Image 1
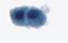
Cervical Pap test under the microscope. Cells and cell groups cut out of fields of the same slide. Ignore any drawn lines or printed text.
{"finding": "parabasal cell(s)", "category": "normal cellular component"}
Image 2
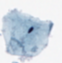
{"finding": "superficial squamous cell(s)", "category": "normal cellular component"}
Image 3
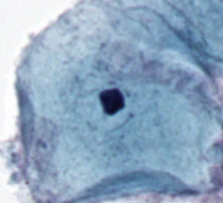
{"finding": "superficial squamous cell(s)", "category": "normal cellular component"}
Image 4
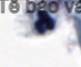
{"finding": "neutrophil(s)"}